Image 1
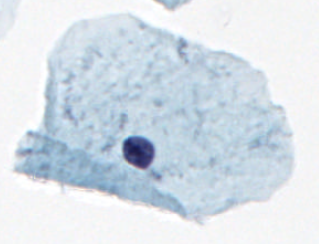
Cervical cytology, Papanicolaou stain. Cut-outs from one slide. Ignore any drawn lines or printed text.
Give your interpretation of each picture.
Read as intermediate squamous cell(s).
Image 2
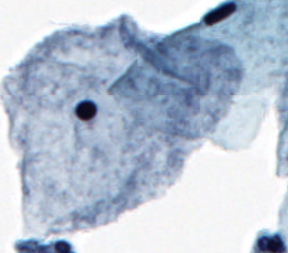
Read as Gardnerella vaginalis.
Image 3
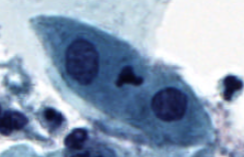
This shows squamous metaplasia.
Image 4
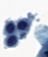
Seen here: atypical squamous cells, cannot exclude HSIL (ASC-H) (category: epithelial cell abnormality, squamous).
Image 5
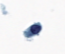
Seen here: squamous metaplasia (category: non-neoplastic finding).